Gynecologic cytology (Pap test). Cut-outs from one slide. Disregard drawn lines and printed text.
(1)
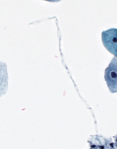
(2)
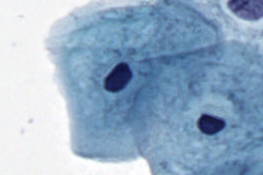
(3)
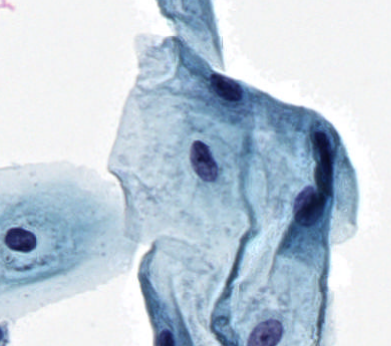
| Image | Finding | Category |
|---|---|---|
| 1 | Candida spp. | organism |
| 2 | intermediate squamous cell(s) | normal cellular component |
| 3 | intermediate squamous cell(s) | normal cellular component |